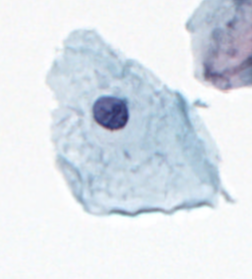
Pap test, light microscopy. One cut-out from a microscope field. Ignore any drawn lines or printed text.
Interpretation: intermediate squamous cell(s).